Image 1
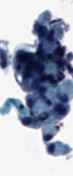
Cervical Pap test under the microscope.
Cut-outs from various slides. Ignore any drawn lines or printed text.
Finding: endocervical glandular cell(s)
Category: normal cellular component
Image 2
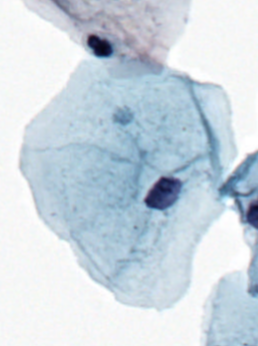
Finding: intermediate squamous cell(s)
Category: normal cellular component